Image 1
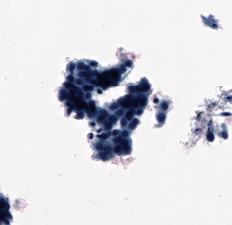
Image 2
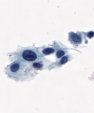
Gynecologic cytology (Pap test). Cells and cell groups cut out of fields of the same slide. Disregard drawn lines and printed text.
Image 1: squamous metaplasia
Image 2: HSIL